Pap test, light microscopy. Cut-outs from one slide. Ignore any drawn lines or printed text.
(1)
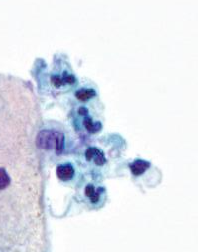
{"finding": "neutrophil(s)"}
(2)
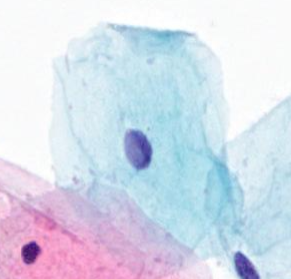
{"finding": "intermediate squamous cell(s)", "category": "normal cellular component"}
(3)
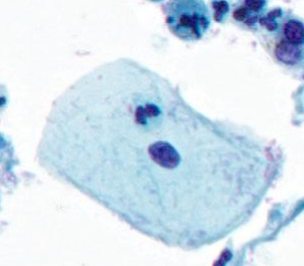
{"finding": "intermediate squamous cell(s)", "category": "normal cellular component"}